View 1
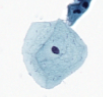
Cervical cytology, Papanicolaou stain.
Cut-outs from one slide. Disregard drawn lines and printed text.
Interpretation: superficial squamous cell(s).
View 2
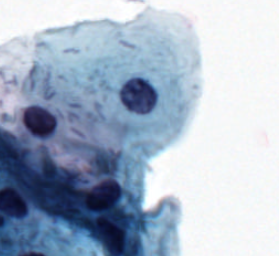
Intermediate squamous cell(s). Category: normal cellular component.
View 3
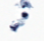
Interpretation: neutrophil(s).
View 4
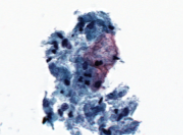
The finding here is neutrophil(s).
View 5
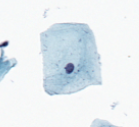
Intermediate squamous cell(s).
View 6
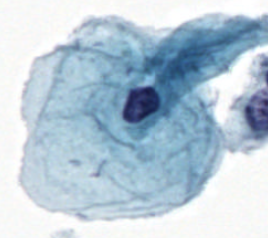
Intermediate squamous cell(s).